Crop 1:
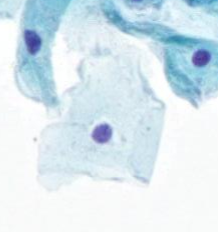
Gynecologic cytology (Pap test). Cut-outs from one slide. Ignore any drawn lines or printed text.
The finding here is superficial squamous cell(s).
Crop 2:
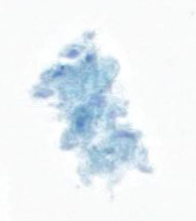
Read as Trichomonas vaginalis.
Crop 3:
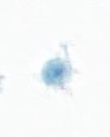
Trichomonas vaginalis. Category: organism.
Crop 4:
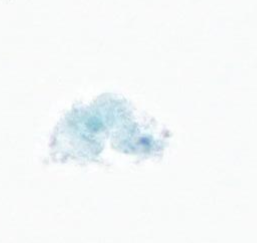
Interpretation: Trichomonas vaginalis.
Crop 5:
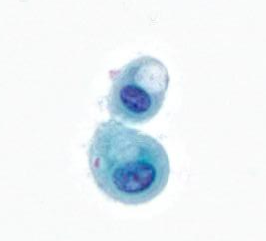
Histiocyte(s).